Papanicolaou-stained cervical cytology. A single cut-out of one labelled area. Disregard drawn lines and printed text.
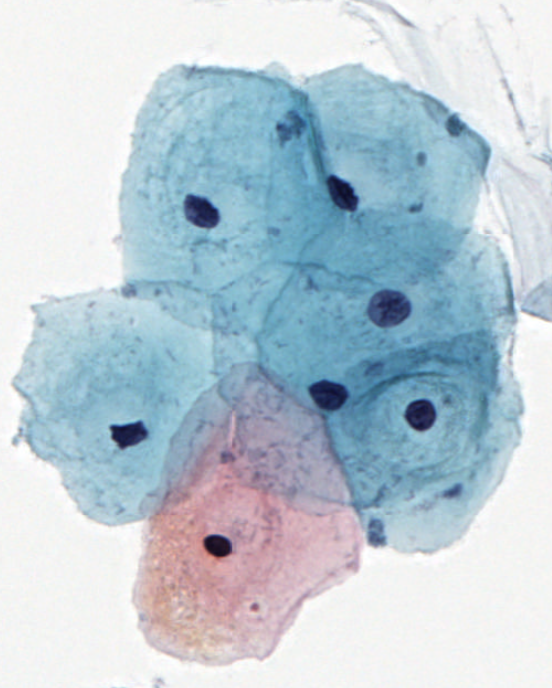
Intermediate squamous cell(s).